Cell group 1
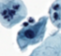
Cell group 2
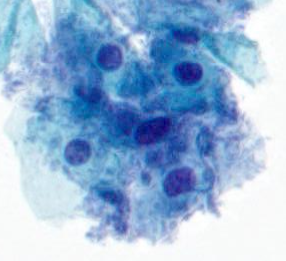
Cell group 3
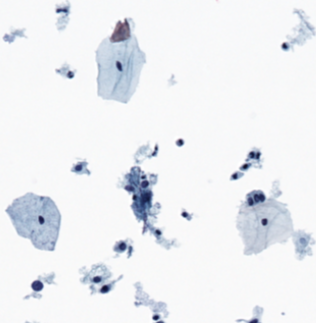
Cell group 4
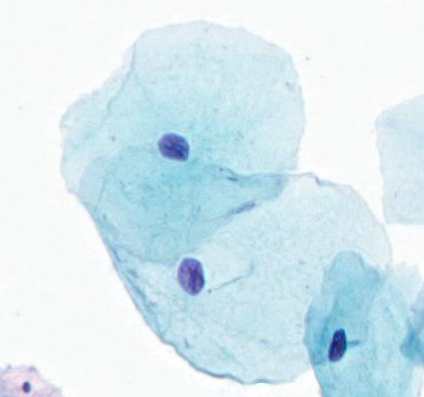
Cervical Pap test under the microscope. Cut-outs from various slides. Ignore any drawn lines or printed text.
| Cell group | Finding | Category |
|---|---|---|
| 1 | ASC-US | epithelial cell abnormality, squamous |
| 2 | Gardnerella vaginalis (shift in flora suggestive of bacterial vaginosis) | organism |
| 3 | superficial squamous cell(s) | normal cellular component |
| 4 | intermediate squamous cell(s) | normal cellular component |